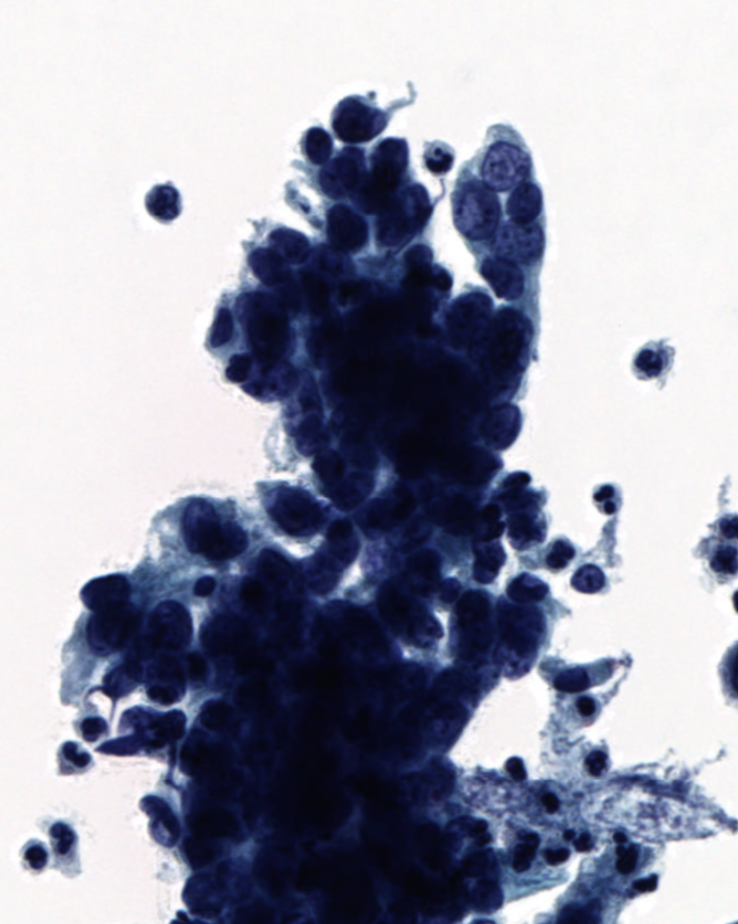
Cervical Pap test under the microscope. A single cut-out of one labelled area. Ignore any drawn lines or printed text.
Finding: squamous cell carcinoma
Category: epithelial cell abnormality, squamous